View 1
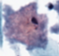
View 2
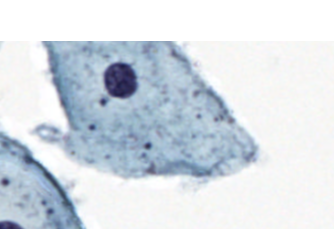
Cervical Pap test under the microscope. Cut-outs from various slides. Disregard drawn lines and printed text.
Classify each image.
View 1: Gardnerella vaginalis (shift in flora suggestive of bacterial vaginosis)
View 2: intermediate squamous cell(s)